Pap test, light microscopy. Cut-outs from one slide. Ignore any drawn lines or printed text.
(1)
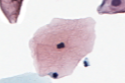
This shows superficial squamous cell(s).
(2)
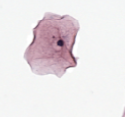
Superficial squamous cell(s).
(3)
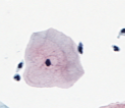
Read as superficial squamous cell(s).